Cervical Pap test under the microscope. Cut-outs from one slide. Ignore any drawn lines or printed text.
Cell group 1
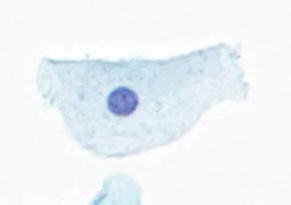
Intermediate squamous cell(s). Category: normal cellular component.
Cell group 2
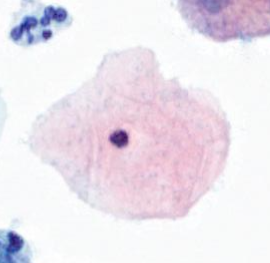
Read as superficial squamous cell(s).
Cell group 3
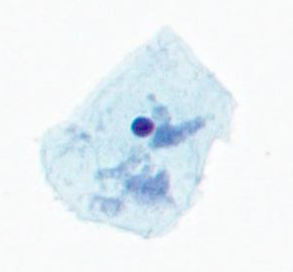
Read as superficial squamous cell(s).
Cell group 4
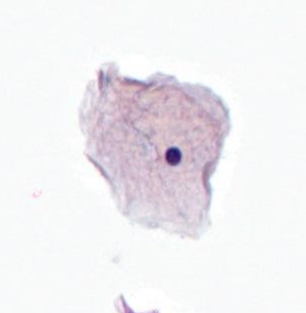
Superficial squamous cell(s). Category: normal cellular component.
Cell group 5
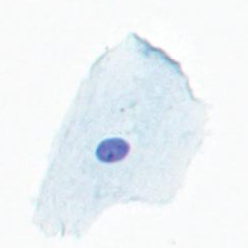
Intermediate squamous cell(s).
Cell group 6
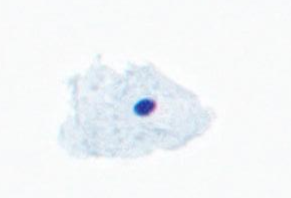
Seen here: intermediate squamous cell(s) (category: normal cellular component).
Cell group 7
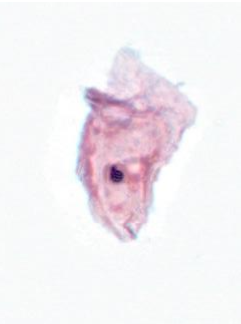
Superficial squamous cell(s).
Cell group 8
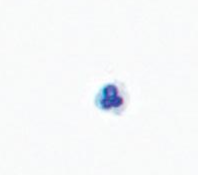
The finding here is neutrophil(s).